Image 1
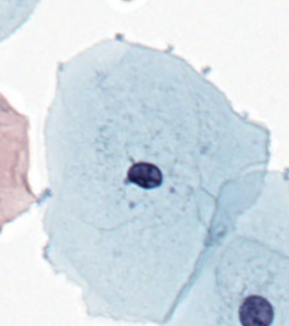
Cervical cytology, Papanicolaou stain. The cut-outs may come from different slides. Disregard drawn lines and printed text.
Read as intermediate squamous cell(s).
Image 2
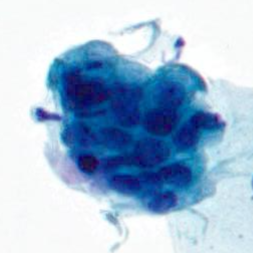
Read as endocervical cell(s).
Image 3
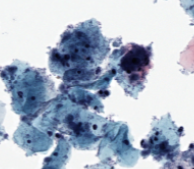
Seen here: shift in flora suggestive of bacterial vaginosis (category: organism).
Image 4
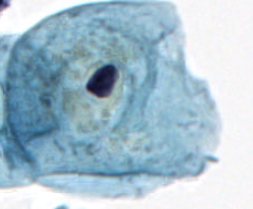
Superficial squamous cell(s). Category: normal cellular component.